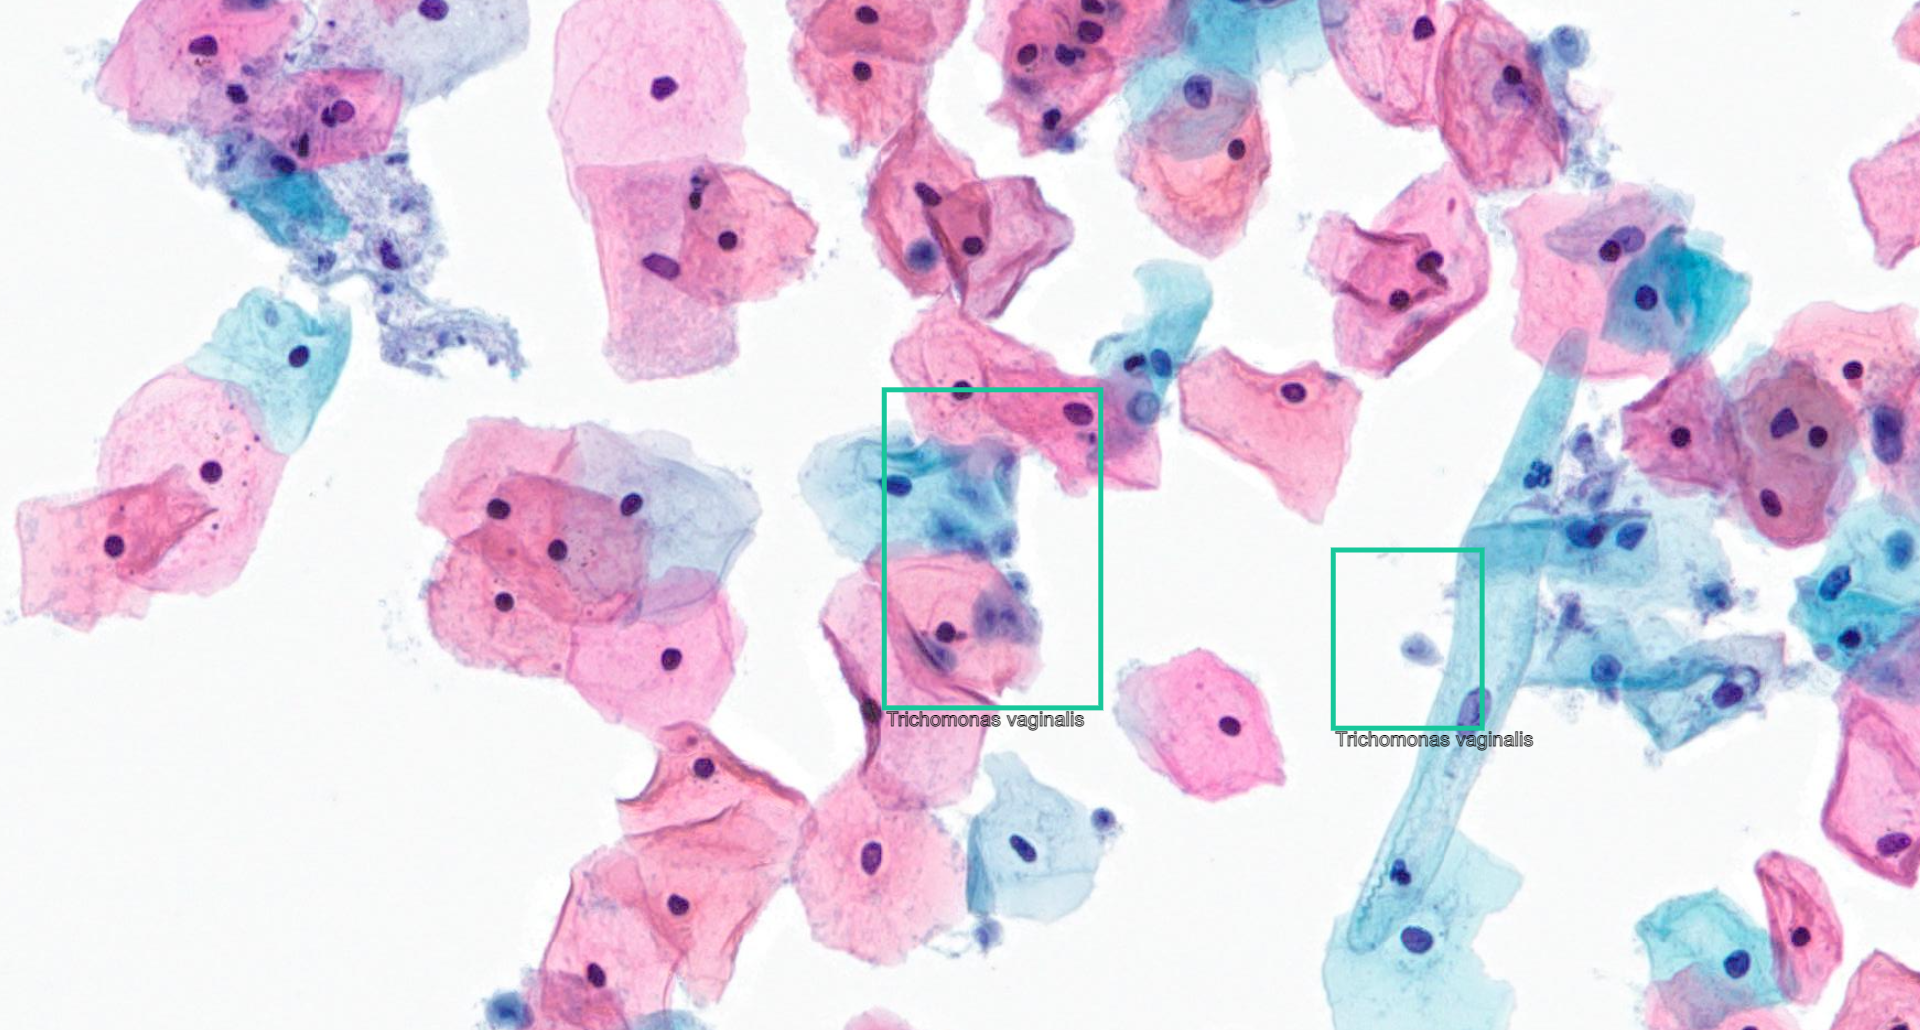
Gynecologic cytology (Pap test).
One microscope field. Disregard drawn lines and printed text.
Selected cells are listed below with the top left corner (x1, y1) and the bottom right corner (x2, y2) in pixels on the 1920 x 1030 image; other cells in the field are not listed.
Superficial squamous cell(s) at x1=397, y1=381, x2=803, y2=758
Squamous cell(s) with a perinuclear halo at x1=762, y1=762, x2=988, y2=1006
Trichomonas vaginalis at x1=884, y1=390, x2=1101, y2=708
Trichomonas vaginalis at x1=1333, y1=550, x2=1482, y2=728
Trichomonas vaginalis at x1=1507, y1=2, x2=1654, y2=137